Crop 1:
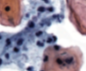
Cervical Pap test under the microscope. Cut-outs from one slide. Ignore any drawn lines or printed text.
Finding: polymorphonuclear neutrophil(s)
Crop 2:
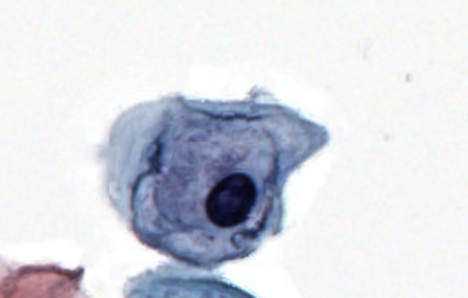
Finding: low-grade squamous intraepithelial lesion (LSIL)
Category: epithelial cell abnormality, squamous
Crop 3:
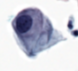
Finding: low-grade squamous intraepithelial lesion (LSIL)
Category: epithelial cell abnormality, squamous